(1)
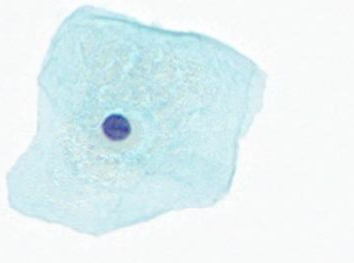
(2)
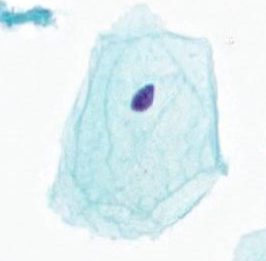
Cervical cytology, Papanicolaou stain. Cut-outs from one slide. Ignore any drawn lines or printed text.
Image 1: intermediate squamous cell(s)
Image 2: intermediate squamous cell(s)